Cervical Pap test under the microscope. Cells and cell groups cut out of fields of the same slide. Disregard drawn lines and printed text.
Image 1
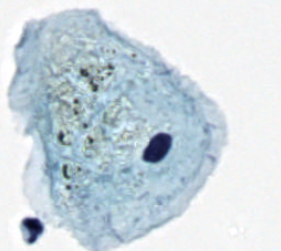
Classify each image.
Superficial squamous cell(s). Category: normal cellular component.
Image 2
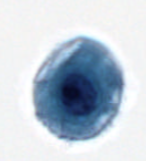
Parabasal cell(s). Category: normal cellular component.
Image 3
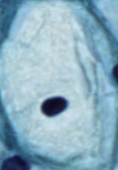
Read as superficial squamous cell(s).
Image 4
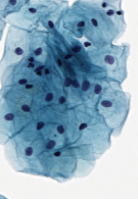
Seen here: intermediate squamous cell(s) (category: normal cellular component).